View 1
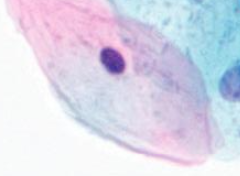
Papanicolaou-stained cervical cytology.
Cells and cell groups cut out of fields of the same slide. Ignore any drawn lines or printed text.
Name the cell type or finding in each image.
Seen here: superficial squamous cell(s) (category: normal cellular component).
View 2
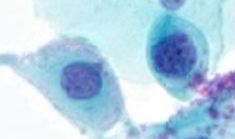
Seen here: squamous metaplasia (category: non-neoplastic finding).
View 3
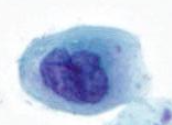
This shows ASC-H.
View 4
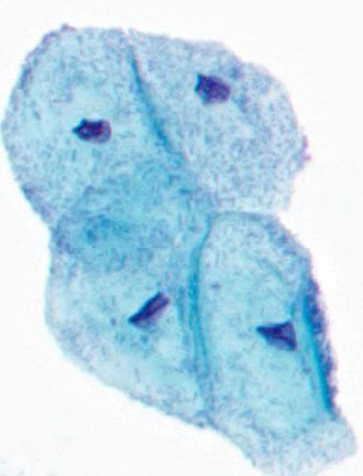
Seen here: shift in flora suggestive of bacterial vaginosis (category: organism).
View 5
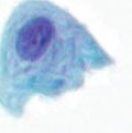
Interpretation: intermediate squamous cell(s).
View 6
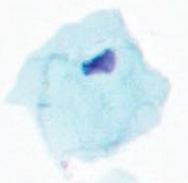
Read as superficial squamous cell(s).
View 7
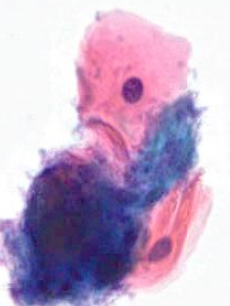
Read as keratotic change.
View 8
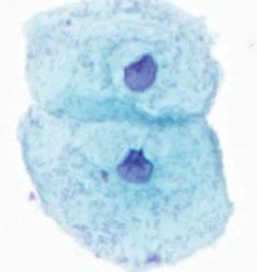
Shift in flora suggestive of bacterial vaginosis.